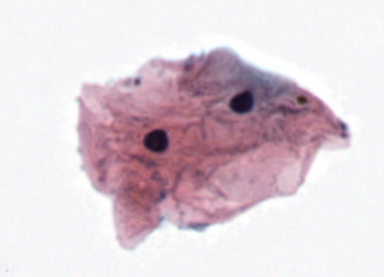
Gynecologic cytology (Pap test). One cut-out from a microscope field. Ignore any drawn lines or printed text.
Finding: superficial squamous cell(s)
Category: normal cellular component